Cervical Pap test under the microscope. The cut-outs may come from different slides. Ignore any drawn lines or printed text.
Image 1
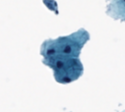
{"finding": "squamous metaplasia", "category": "non-neoplastic finding"}
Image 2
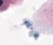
{"finding": "Trichomonas vaginalis", "category": "organism"}
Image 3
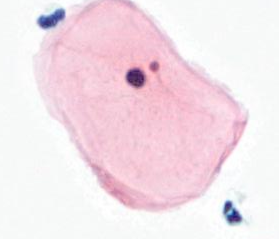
{"finding": "superficial squamous cell(s)", "category": "normal cellular component"}
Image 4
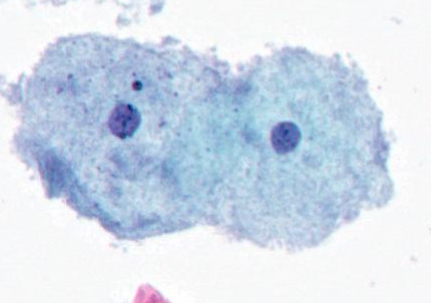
{"finding": "Gardnerella vaginalis", "category": "organism"}
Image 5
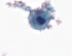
{"finding": "squamous metaplasia", "category": "non-neoplastic finding"}
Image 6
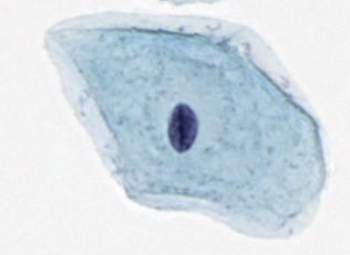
{"finding": "intermediate squamous cell(s)", "category": "normal cellular component"}
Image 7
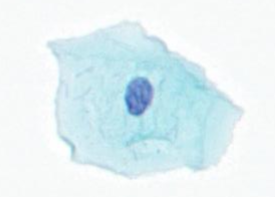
{"finding": "intermediate squamous cell(s)", "category": "normal cellular component"}
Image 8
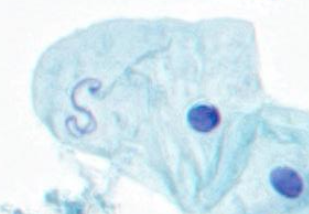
{"finding": "intermediate squamous cell(s)", "category": "normal cellular component"}